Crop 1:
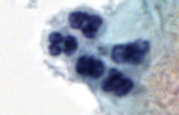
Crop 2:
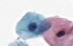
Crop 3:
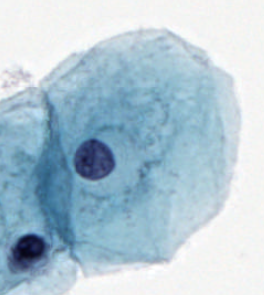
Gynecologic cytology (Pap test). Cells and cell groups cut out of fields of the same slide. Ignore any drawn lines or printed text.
Crop 1: neutrophil(s)
Crop 2: squamous metaplasia
Crop 3: intermediate squamous cell(s)